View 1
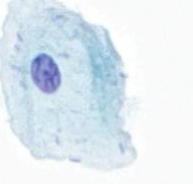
Cervical cytology, Papanicolaou stain.
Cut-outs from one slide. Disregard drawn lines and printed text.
Intermediate squamous cell(s).
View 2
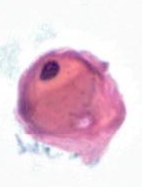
Seen here: superficial squamous cell(s) (category: normal cellular component).
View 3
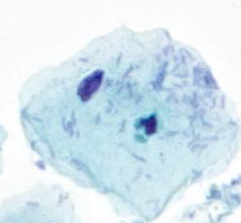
This shows superficial squamous cell(s).
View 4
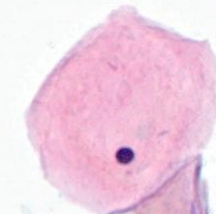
Superficial squamous cell(s). Category: normal cellular component.
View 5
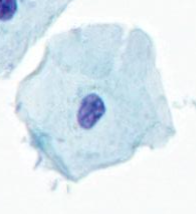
The finding here is intermediate squamous cell(s).
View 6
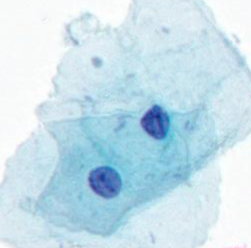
Intermediate squamous cell(s).